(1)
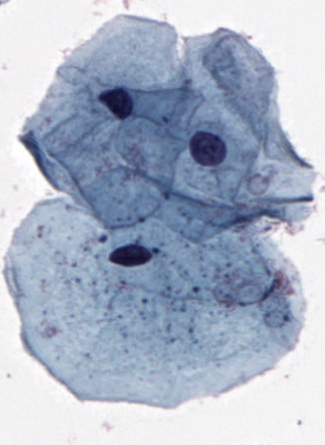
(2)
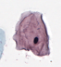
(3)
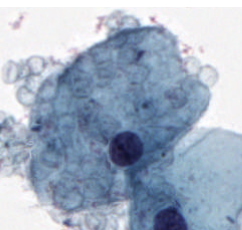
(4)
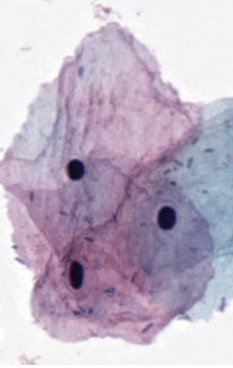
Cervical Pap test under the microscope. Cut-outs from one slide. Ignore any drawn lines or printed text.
Image 1: intermediate squamous cell(s)
Image 2: superficial squamous cell(s)
Image 3: intermediate squamous cell(s)
Image 4: superficial squamous cell(s)